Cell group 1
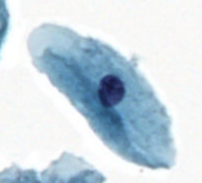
Pap test, light microscopy.
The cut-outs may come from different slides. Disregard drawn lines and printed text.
The finding here is intermediate squamous cell(s).
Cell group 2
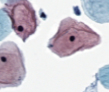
Seen here: superficial squamous cell(s) (category: normal cellular component).
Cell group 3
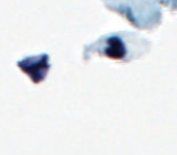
Interpretation: polymorphonuclear neutrophil(s).
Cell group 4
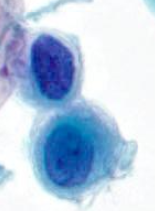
Seen here: HSIL (category: epithelial cell abnormality, squamous).
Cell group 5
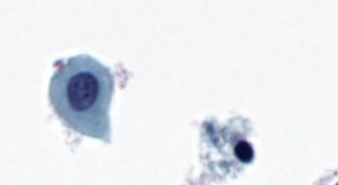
Interpretation: parabasal cell(s).
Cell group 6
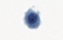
Interpretation: basal cell(s).
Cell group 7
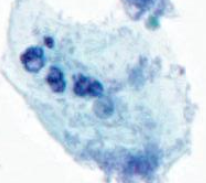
Read as superficial squamous cell(s).
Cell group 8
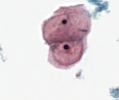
The finding here is superficial squamous cell(s).